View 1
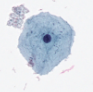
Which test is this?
Cervical Pap test under the microscope.
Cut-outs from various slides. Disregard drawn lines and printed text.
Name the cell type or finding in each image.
Seen here: intermediate squamous cell(s) (category: normal cellular component).
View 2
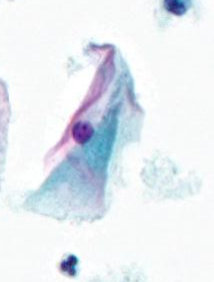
This shows superficial squamous cell(s).